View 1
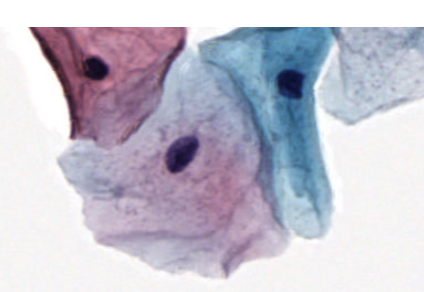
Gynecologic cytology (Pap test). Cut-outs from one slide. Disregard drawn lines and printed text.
Finding: Gardnerella vaginalis
Category: organism
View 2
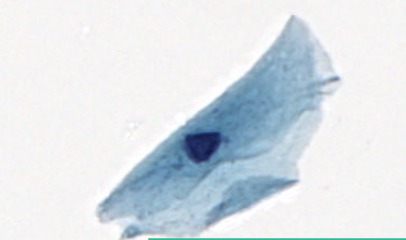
Finding: intermediate squamous cell(s)
Category: normal cellular component
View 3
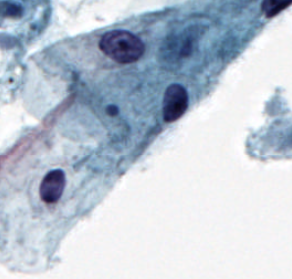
Finding: Gardnerella vaginalis
Category: organism
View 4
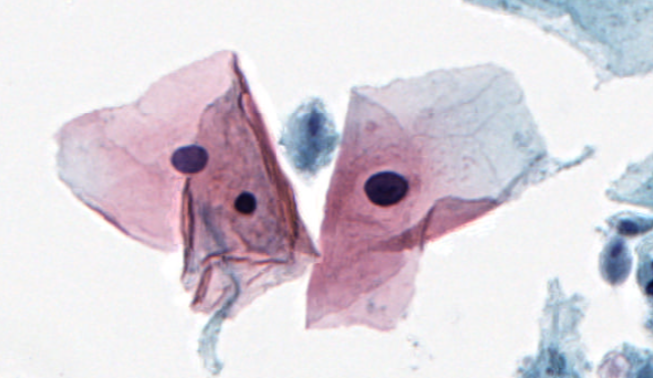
Finding: superficial squamous cell(s)
Category: normal cellular component